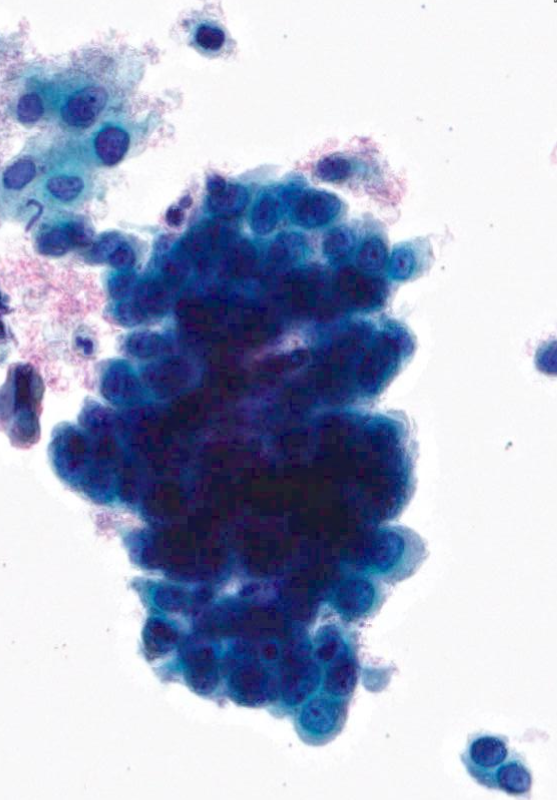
Papanicolaou-stained cervical cytology.
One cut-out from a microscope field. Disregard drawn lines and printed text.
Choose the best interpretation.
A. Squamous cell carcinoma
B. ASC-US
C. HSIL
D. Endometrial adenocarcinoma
C. HSIL